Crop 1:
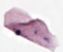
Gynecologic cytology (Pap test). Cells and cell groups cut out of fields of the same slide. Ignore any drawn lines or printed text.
{"finding": "superficial squamous cell(s)", "category": "normal cellular component"}
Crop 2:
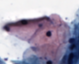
{"finding": "superficial squamous cell(s)", "category": "normal cellular component"}
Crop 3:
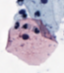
{"finding": "superficial squamous cell(s)", "category": "normal cellular component"}
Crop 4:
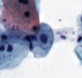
{"finding": "parabasal cell(s)", "category": "normal cellular component"}